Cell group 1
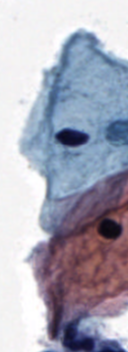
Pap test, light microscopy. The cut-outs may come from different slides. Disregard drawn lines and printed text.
Seen here: superficial squamous cell(s) (category: normal cellular component).
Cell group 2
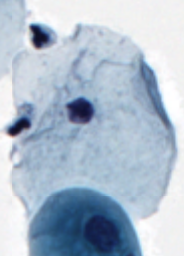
Seen here: intermediate squamous cell(s) (category: normal cellular component).
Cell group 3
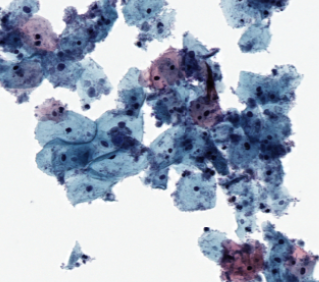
The finding here is Gardnerella vaginalis (shift in flora suggestive of bacterial vaginosis).
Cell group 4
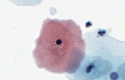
The finding here is superficial squamous cell(s).
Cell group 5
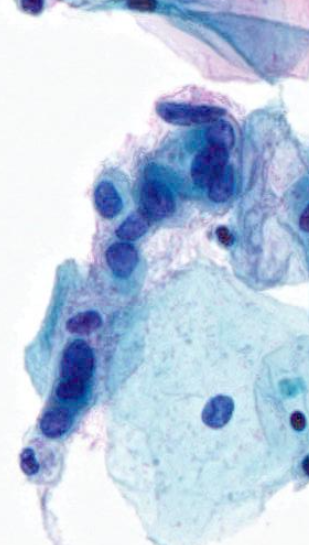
Interpretation: squamous metaplasia.